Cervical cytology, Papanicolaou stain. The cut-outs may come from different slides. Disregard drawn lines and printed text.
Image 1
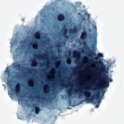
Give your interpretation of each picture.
Gardnerella vaginalis (shift in flora suggestive of bacterial vaginosis).
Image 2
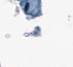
The finding here is Trichomonas vaginalis.
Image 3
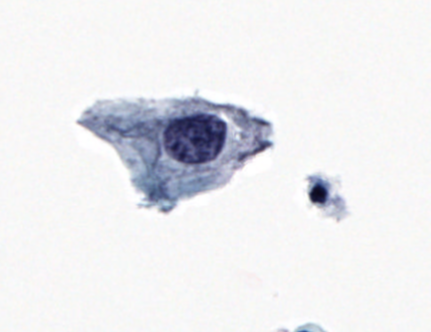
Interpretation: low-grade squamous intraepithelial lesion (LSIL).